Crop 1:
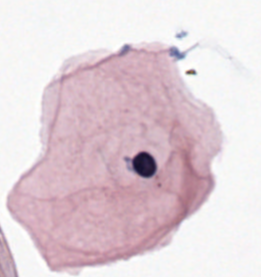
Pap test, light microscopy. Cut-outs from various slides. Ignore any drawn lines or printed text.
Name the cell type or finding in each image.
Superficial squamous cell(s).
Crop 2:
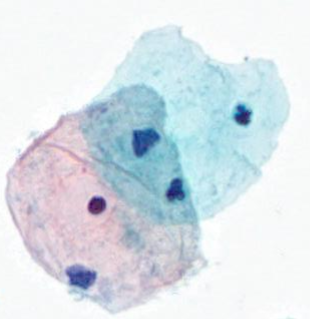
Interpretation: superficial squamous cell(s).
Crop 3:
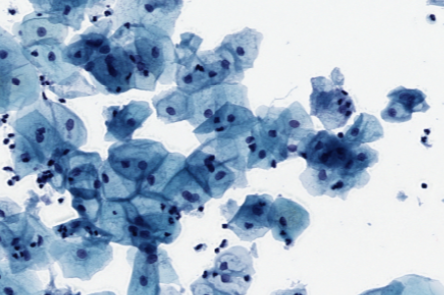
Intermediate squamous cell(s). Category: normal cellular component.
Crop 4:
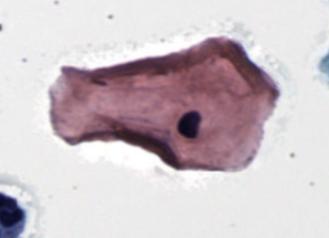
This shows superficial squamous cell(s).